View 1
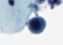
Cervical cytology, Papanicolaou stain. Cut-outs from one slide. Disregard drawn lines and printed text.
Finding: squamous metaplasia
Category: non-neoplastic finding
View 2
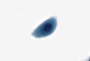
Finding: squamous metaplasia
Category: non-neoplastic finding
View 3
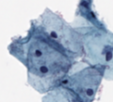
Finding: shift in flora suggestive of bacterial vaginosis
Category: organism